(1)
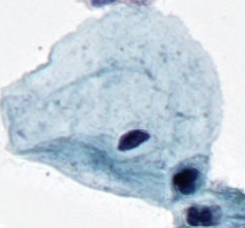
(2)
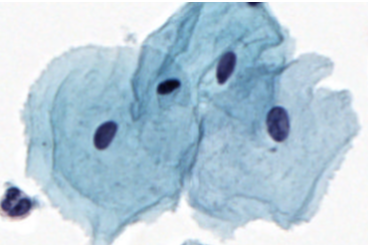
Cervical cytology, Papanicolaou stain.
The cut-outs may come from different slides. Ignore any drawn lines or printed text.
Image 1: intermediate squamous cell(s)
Image 2: intermediate squamous cell(s)